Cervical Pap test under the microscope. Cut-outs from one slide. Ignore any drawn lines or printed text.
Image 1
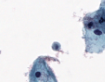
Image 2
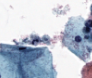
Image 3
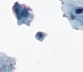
Image 1: Trichomonas vaginalis
Image 2: Trichomonas vaginalis
Image 3: Trichomonas vaginalis